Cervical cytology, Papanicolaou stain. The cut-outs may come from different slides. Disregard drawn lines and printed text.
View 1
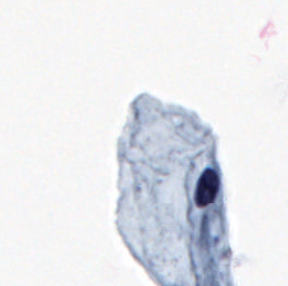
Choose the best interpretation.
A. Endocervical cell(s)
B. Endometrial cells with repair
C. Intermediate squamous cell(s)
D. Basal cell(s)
C. Intermediate squamous cell(s)
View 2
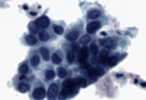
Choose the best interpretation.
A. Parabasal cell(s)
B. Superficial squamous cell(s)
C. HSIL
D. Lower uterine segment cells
C. HSIL